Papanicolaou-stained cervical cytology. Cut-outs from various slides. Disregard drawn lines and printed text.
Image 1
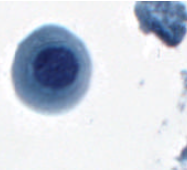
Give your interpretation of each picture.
Read as parabasal cell(s).
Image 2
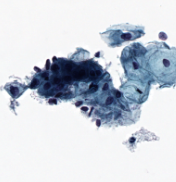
Interpretation: atypical squamous cells of undetermined significance (ASC-US).
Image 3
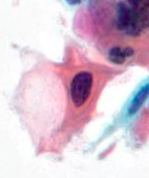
Squamous cell carcinoma (SCC).
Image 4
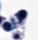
ASC-H. Category: epithelial cell abnormality, squamous.
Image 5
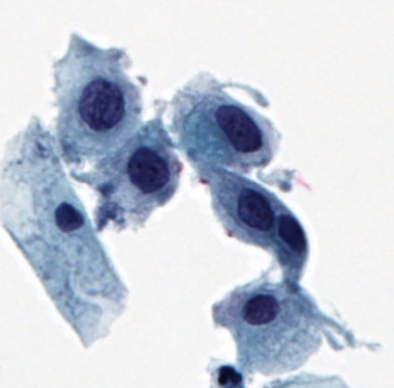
Interpretation: squamous metaplasia.
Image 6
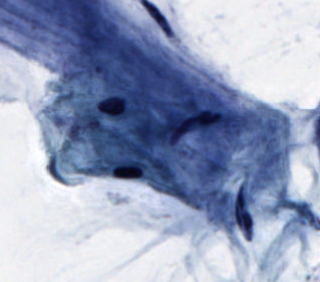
Interpretation: intermediate squamous cell(s).